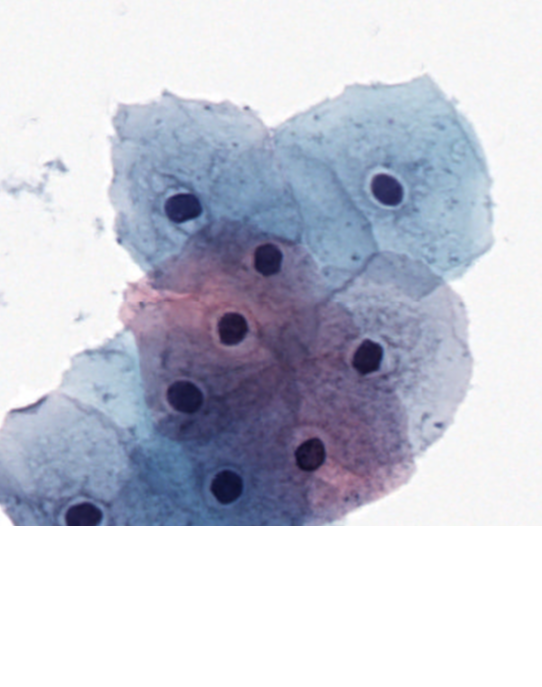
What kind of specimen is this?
Pap test, light microscopy.
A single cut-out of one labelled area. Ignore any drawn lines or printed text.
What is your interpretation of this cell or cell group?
The finding here is superficial squamous cell(s).